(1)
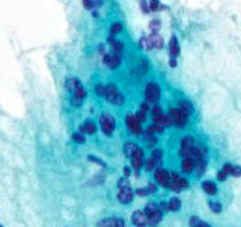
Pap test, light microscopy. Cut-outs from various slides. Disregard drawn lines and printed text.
Finding: polymorphonuclear neutrophil(s)
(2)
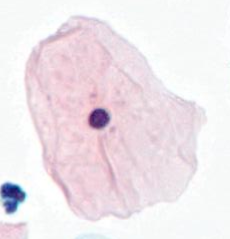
Finding: superficial squamous cell(s)
Category: normal cellular component
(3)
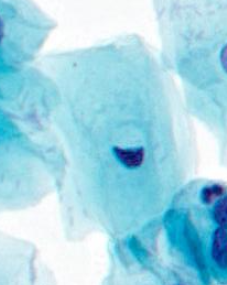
Finding: superficial squamous cell(s)
Category: normal cellular component
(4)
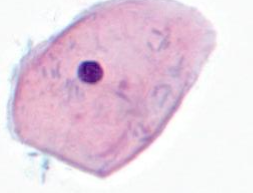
Finding: superficial squamous cell(s)
Category: normal cellular component
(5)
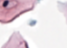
Finding: Trichomonas vaginalis
Category: organism